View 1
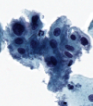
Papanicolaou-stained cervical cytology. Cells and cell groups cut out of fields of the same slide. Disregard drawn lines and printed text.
Finding: high-grade squamous intraepithelial lesion (HSIL)
Category: epithelial cell abnormality, squamous
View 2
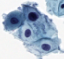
Finding: low-grade squamous intraepithelial lesion (LSIL)
Category: epithelial cell abnormality, squamous
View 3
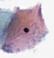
Finding: superficial squamous cell(s)
Category: normal cellular component
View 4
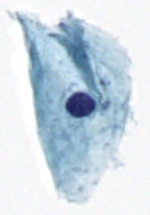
Finding: intermediate squamous cell(s)
Category: normal cellular component